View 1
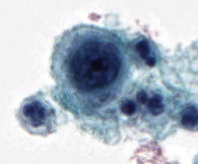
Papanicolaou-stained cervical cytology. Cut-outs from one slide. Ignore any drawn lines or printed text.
HSIL. Category: epithelial cell abnormality, squamous.
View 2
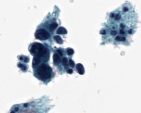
This shows HSIL.